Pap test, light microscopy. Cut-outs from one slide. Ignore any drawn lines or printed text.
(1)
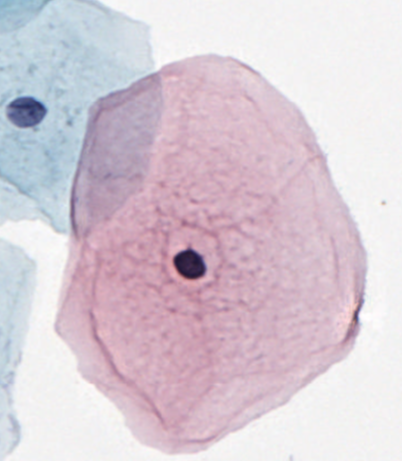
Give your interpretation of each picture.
Interpretation: superficial squamous cell(s).
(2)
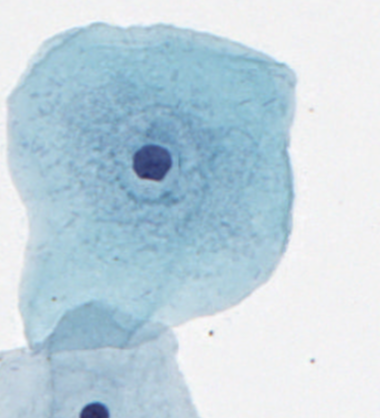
Intermediate squamous cell(s). Category: normal cellular component.
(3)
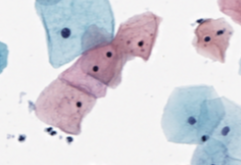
Seen here: superficial squamous cell(s) (category: normal cellular component).
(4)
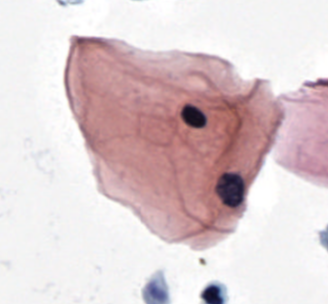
The finding here is superficial squamous cell(s).
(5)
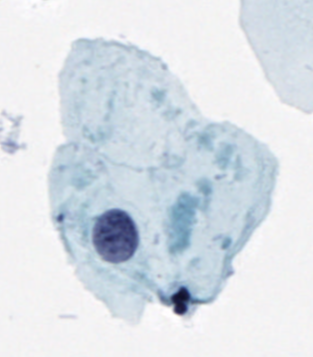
Intermediate squamous cell(s). Category: normal cellular component.